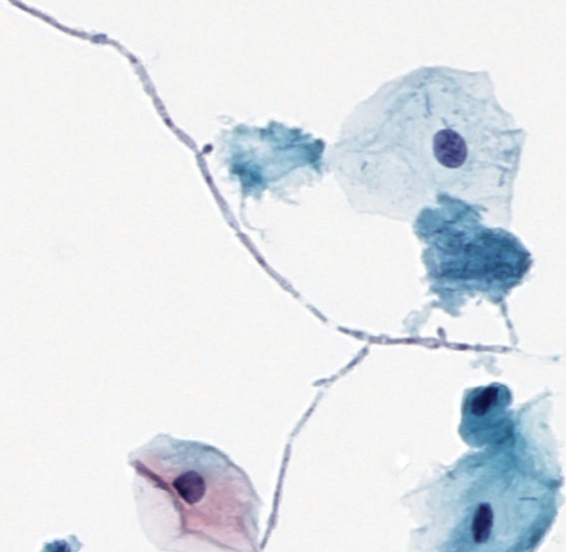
Gynecologic cytology (Pap test).
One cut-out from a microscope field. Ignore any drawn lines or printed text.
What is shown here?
Interpretation: fungal organisms morphologically consistent with Candida spp.